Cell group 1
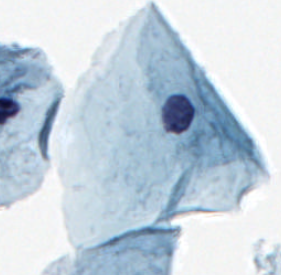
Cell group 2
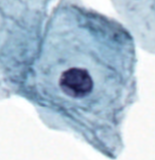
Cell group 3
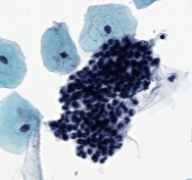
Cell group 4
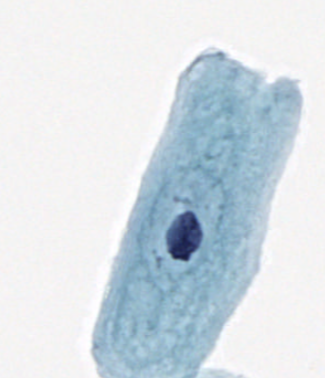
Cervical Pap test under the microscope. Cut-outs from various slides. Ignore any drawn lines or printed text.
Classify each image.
Cell group 1: intermediate squamous cell(s)
Cell group 2: intermediate squamous cell(s)
Cell group 3: polymorphonuclear neutrophil(s)
Cell group 4: intermediate squamous cell(s)